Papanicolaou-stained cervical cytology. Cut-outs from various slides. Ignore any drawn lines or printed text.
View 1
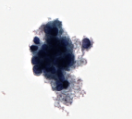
The finding here is HSIL.
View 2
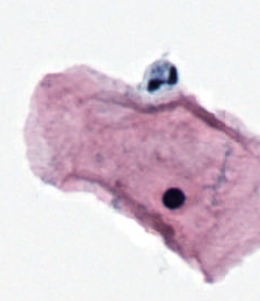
Superficial squamous cell(s). Category: normal cellular component.
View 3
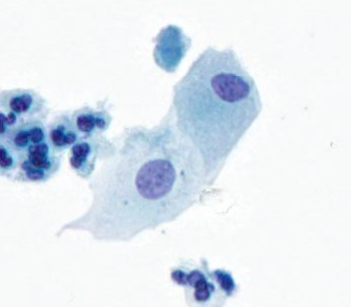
ASC-US.